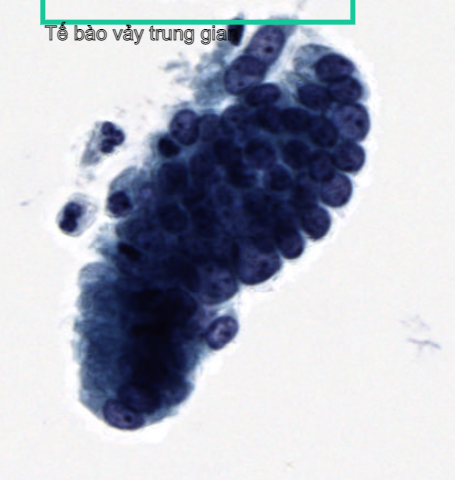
Cervical cytology, Papanicolaou stain.
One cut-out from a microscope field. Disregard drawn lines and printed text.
Interpretation: endocervical cell(s).